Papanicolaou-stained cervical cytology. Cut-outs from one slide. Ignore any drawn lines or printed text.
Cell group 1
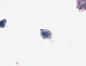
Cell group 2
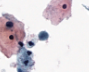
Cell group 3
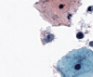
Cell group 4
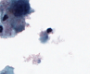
Cell group 1: Trichomonas vaginalis
Cell group 2: Trichomonas vaginalis
Cell group 3: Trichomonas vaginalis
Cell group 4: Trichomonas vaginalis